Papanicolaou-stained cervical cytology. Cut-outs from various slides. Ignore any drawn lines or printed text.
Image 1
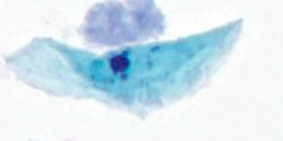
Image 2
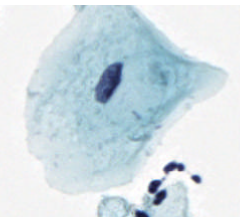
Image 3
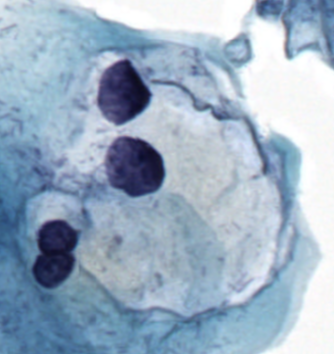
Image 1: superficial squamous cell(s)
Image 2: intermediate squamous cell(s)
Image 3: low-grade squamous intraepithelial lesion (LSIL)